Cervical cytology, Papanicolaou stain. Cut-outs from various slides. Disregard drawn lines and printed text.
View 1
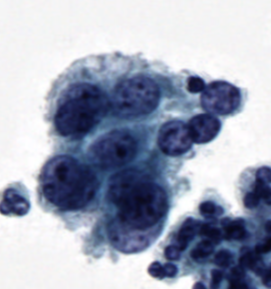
{"finding": "HSIL", "category": "epithelial cell abnormality, squamous"}
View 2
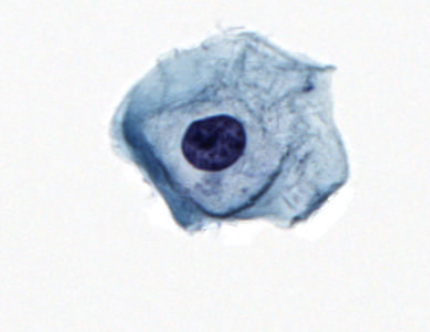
{"finding": "LSIL", "category": "epithelial cell abnormality, squamous"}